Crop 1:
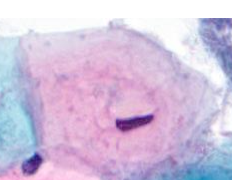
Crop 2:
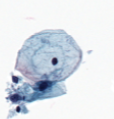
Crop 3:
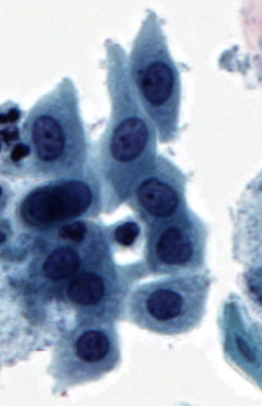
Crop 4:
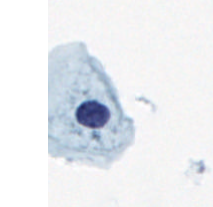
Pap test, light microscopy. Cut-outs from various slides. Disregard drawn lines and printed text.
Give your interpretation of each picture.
Crop 1: superficial squamous cell(s)
Crop 2: superficial squamous cell(s)
Crop 3: squamous metaplasia
Crop 4: intermediate squamous cell(s)